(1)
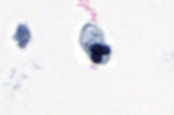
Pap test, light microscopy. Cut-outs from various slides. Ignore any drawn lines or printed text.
The finding here is polymorphonuclear neutrophil(s).
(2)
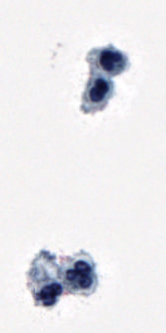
Read as polymorphonuclear neutrophil(s).
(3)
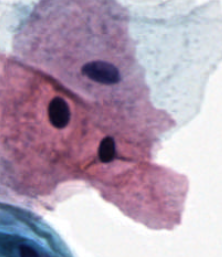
Superficial squamous cell(s).